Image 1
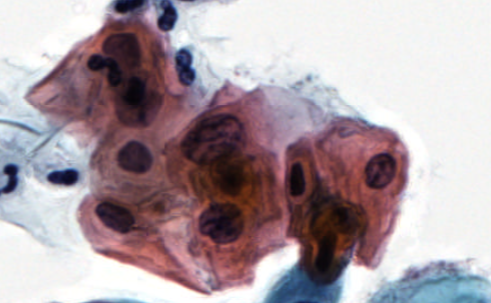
Papanicolaou-stained cervical cytology.
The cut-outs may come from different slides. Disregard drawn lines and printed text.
Seen here: ASC-US (category: epithelial cell abnormality, squamous).
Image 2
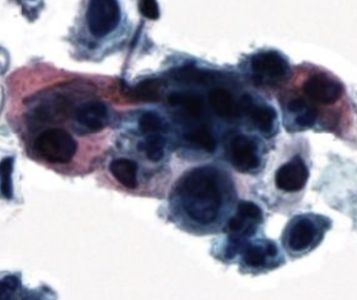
High-grade squamous intraepithelial lesion (HSIL). Category: epithelial cell abnormality, squamous.
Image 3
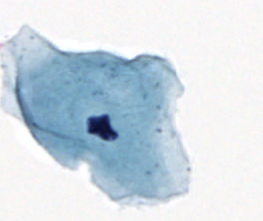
The finding here is superficial squamous cell(s).